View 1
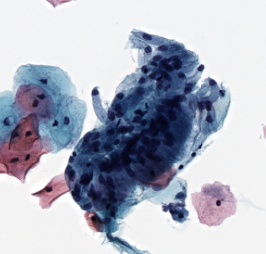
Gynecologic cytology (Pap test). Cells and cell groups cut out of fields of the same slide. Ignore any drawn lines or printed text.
This shows endocervical glandular cell(s).
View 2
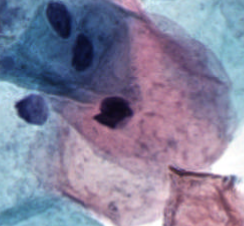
The finding here is superficial squamous cell(s).
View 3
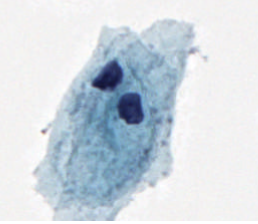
The finding here is intermediate squamous cell(s).
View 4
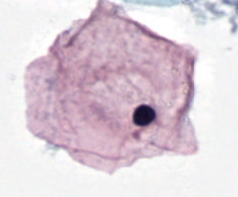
Superficial squamous cell(s). Category: normal cellular component.